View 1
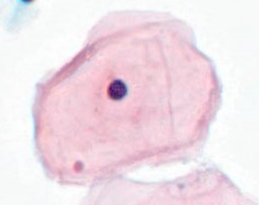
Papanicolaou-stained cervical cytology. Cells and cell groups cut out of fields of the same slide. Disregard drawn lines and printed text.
{"finding": "superficial squamous cell(s)", "category": "normal cellular component"}
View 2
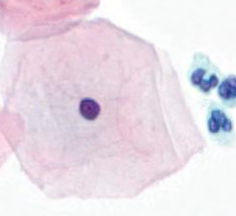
{"finding": "superficial squamous cell(s)", "category": "normal cellular component"}